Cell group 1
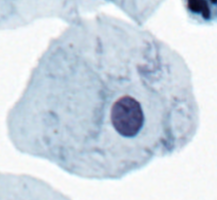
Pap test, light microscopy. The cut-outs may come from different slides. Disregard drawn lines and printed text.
Read as intermediate squamous cell(s).
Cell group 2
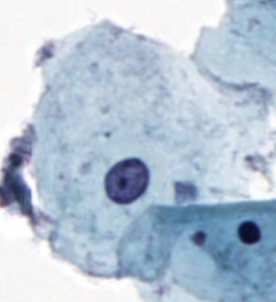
Intermediate squamous cell(s). Category: normal cellular component.
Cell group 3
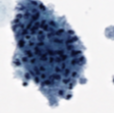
Read as neutrophil(s).
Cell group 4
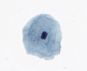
Seen here: intermediate squamous cell(s) (category: normal cellular component).
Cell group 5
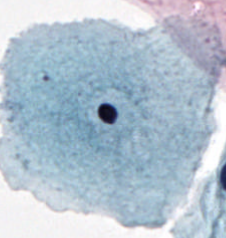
Read as superficial squamous cell(s).